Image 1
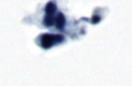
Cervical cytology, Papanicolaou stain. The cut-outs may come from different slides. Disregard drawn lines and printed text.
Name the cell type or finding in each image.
Read as neutrophil(s).
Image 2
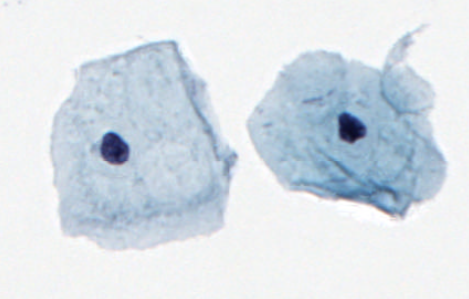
The finding here is superficial squamous cell(s).
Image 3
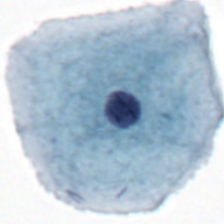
The finding here is intermediate squamous cell(s).
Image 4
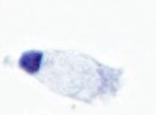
Read as endocervical glandular cell(s).
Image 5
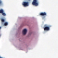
Squamous cell(s) with a perinuclear halo.
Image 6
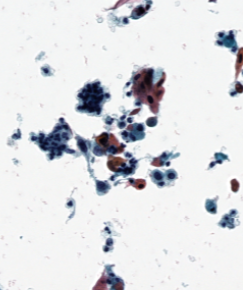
This shows squamous cell carcinoma.
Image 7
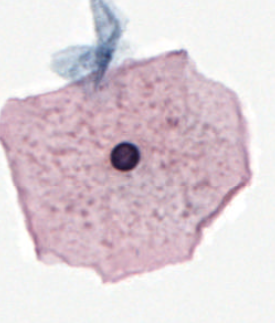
Superficial squamous cell(s).
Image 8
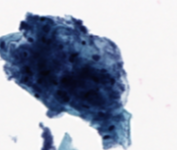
Interpretation: Gardnerella vaginalis (shift in flora suggestive of bacterial vaginosis).